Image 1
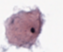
Cervical Pap test under the microscope.
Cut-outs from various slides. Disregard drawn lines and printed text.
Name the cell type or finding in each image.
The finding here is superficial squamous cell(s).
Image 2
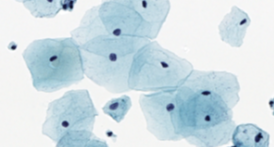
Seen here: superficial squamous cell(s) (category: normal cellular component).
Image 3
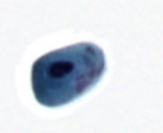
This shows squamous metaplasia.
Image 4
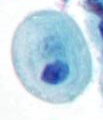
Intermediate squamous cell(s).
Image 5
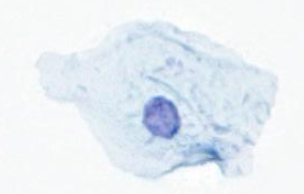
Intermediate squamous cell(s).
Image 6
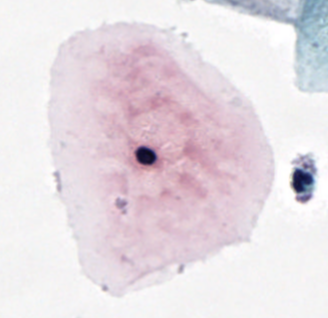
The finding here is superficial squamous cell(s).